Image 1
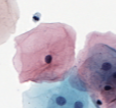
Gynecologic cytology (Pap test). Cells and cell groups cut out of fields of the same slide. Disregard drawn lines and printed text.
The finding here is intermediate squamous cell(s).
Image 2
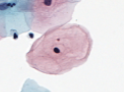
This shows superficial squamous cell(s).
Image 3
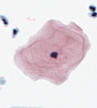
Seen here: superficial squamous cell(s) (category: normal cellular component).
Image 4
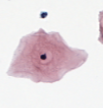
The finding here is superficial squamous cell(s).
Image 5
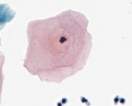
Superficial squamous cell(s). Category: normal cellular component.
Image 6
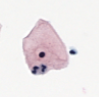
The finding here is superficial squamous cell(s).
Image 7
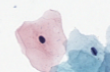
The finding here is superficial squamous cell(s).
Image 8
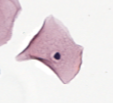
Seen here: superficial squamous cell(s) (category: normal cellular component).